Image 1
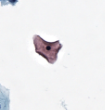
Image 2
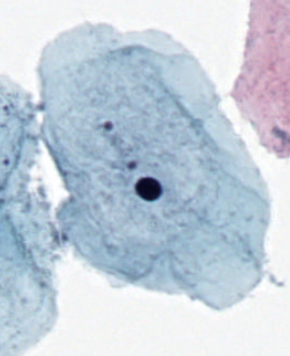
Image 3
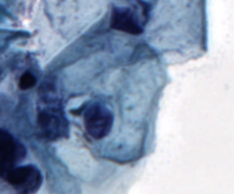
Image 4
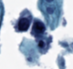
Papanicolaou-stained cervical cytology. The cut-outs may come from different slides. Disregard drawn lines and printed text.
Image 1: superficial squamous cell(s)
Image 2: superficial squamous cell(s)
Image 3: intermediate squamous cell(s)
Image 4: atypical squamous cells, cannot exclude HSIL (ASC-H)